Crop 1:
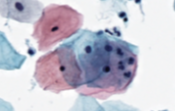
Gynecologic cytology (Pap test).
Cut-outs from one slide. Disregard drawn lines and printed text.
This shows superficial squamous cell(s).
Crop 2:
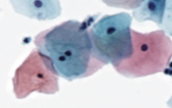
This shows intermediate squamous cell(s).
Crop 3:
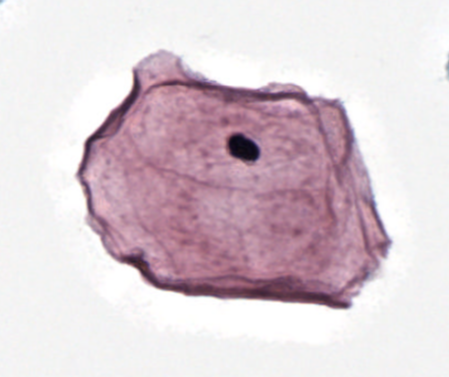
Read as superficial squamous cell(s).
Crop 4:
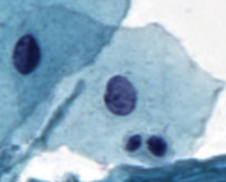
Intermediate squamous cell(s).
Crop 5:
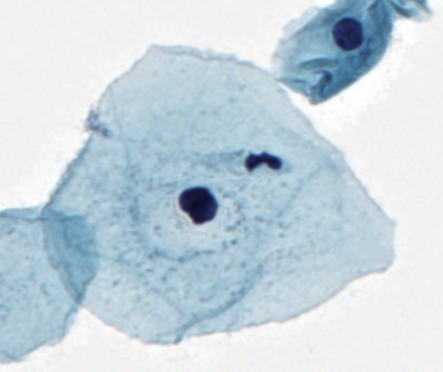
This shows intermediate squamous cell(s).